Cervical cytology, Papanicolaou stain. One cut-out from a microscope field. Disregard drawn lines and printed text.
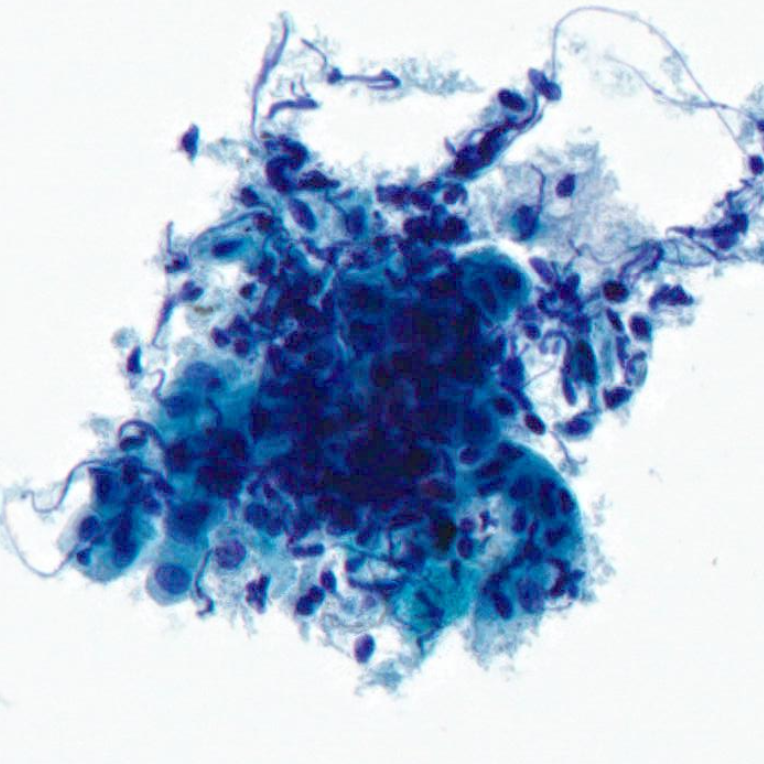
Finding: parabasal cell(s)
Category: normal cellular component